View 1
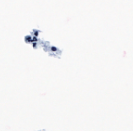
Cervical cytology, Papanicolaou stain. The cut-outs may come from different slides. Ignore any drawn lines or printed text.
The finding here is polymorphonuclear neutrophil(s).
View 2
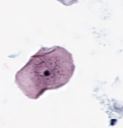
This shows superficial squamous cell(s).
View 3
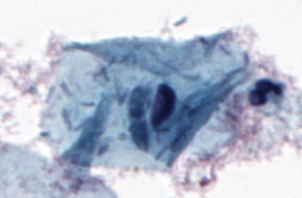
Read as intermediate squamous cell(s).
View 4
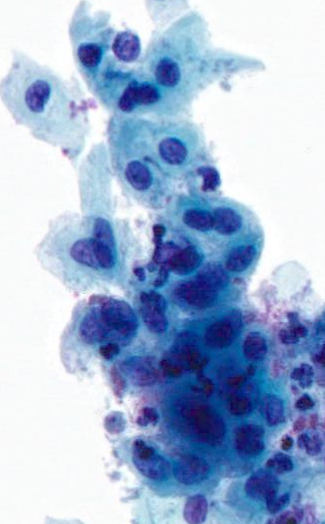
Read as ASC-US.
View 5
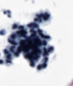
This shows endocervical cell(s).
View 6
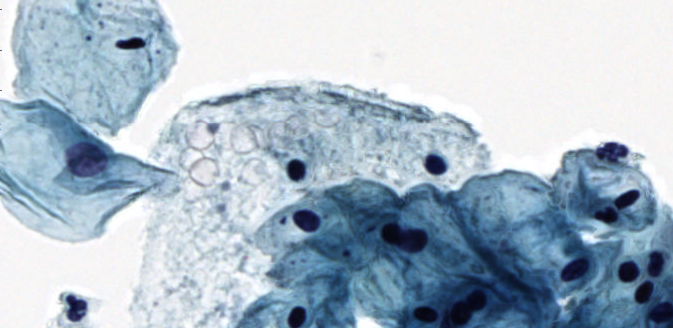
Intermediate squamous cell(s). Category: normal cellular component.